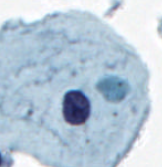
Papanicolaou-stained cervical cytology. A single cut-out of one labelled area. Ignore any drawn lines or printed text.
Seen here: intermediate squamous cell(s) (category: normal cellular component).